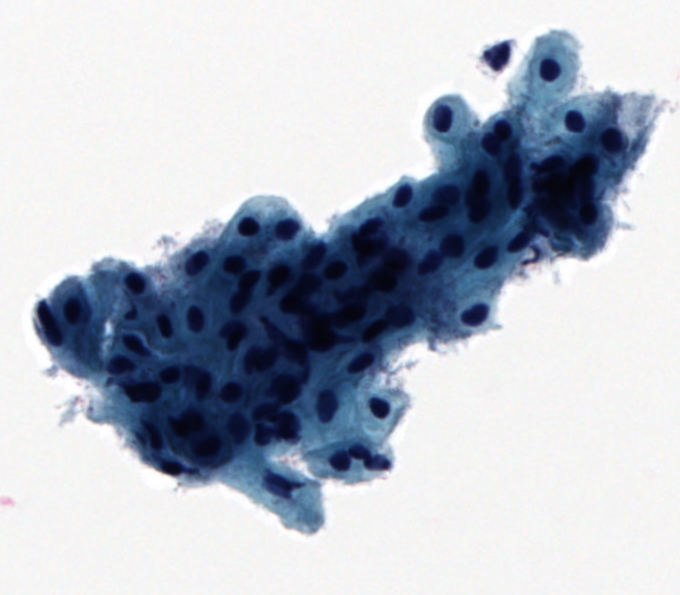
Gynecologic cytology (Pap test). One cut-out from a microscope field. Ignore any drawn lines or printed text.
Seen here: squamous metaplasia (category: non-neoplastic finding).